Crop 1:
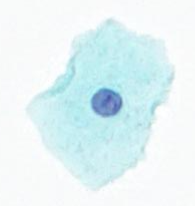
Pap test, light microscopy.
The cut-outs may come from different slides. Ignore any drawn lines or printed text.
Interpretation: intermediate squamous cell(s).
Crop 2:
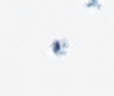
This shows Trichomonas vaginalis.